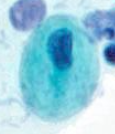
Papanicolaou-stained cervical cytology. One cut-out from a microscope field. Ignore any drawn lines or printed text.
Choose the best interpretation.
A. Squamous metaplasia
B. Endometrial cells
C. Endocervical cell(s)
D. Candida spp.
A. Squamous metaplasia